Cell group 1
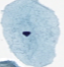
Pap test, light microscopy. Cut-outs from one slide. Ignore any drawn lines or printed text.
Finding: superficial squamous cell(s)
Category: normal cellular component
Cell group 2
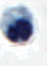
Finding: neutrophil(s)
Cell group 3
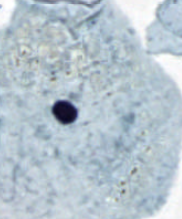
Finding: superficial squamous cell(s)
Category: normal cellular component